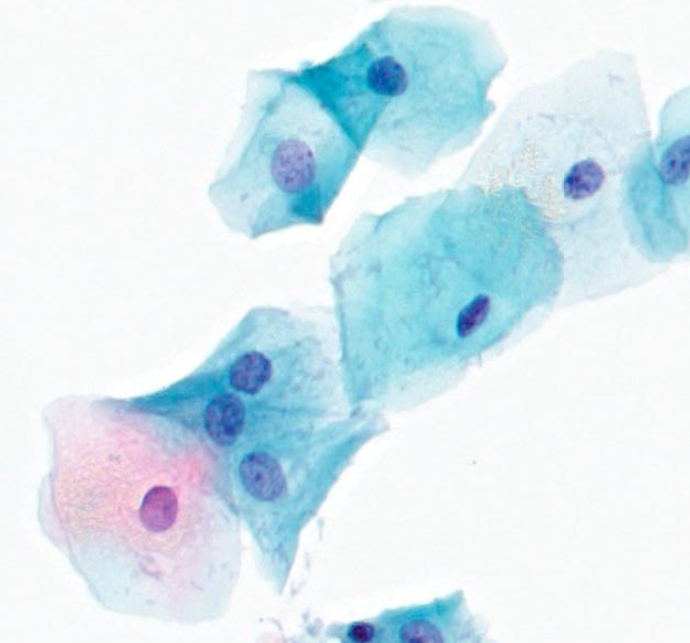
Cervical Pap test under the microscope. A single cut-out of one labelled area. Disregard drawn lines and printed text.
Intermediate squamous cell(s). Category: normal cellular component.